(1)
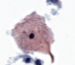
Pap test, light microscopy.
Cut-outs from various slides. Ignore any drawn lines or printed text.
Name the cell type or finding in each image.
The finding here is superficial squamous cell(s).
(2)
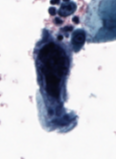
Seen here: cellular changes consistent with herpes simplex virus (category: organism).
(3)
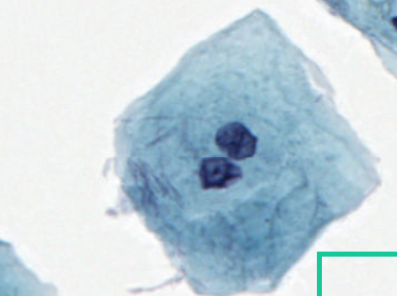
The finding here is intermediate squamous cell(s).
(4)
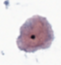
This shows superficial squamous cell(s).
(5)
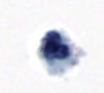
The finding here is neutrophil(s).